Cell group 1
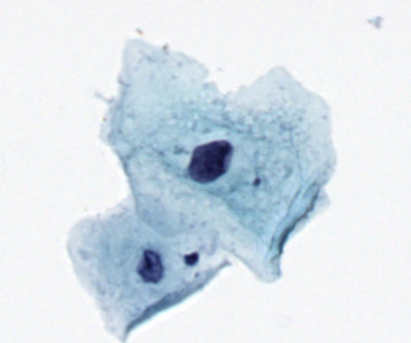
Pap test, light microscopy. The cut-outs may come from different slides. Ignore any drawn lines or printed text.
Intermediate squamous cell(s).
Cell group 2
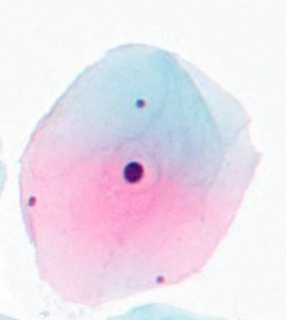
The finding here is superficial squamous cell(s).